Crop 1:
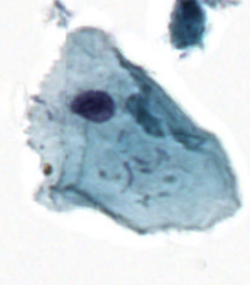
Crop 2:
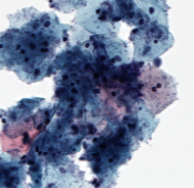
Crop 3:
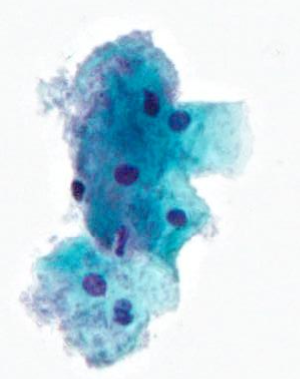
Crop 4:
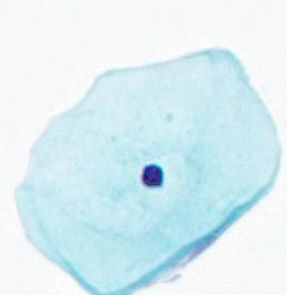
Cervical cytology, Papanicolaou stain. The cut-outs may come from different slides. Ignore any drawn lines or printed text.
Crop 1: intermediate squamous cell(s)
Crop 2: shift in flora suggestive of bacterial vaginosis
Crop 3: shift in flora suggestive of bacterial vaginosis
Crop 4: superficial squamous cell(s)